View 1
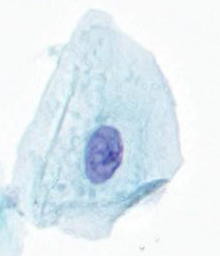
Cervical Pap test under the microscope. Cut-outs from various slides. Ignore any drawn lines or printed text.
{"finding": "intermediate squamous cell(s)", "category": "normal cellular component"}
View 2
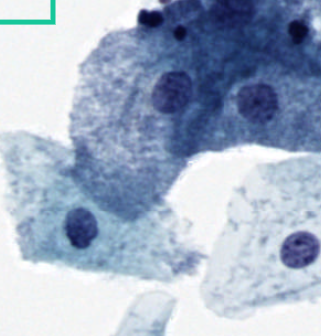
{"finding": "Gardnerella vaginalis", "category": "organism"}
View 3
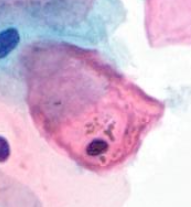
{"finding": "superficial squamous cell(s)", "category": "normal cellular component"}
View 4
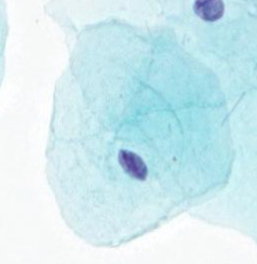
{"finding": "intermediate squamous cell(s)", "category": "normal cellular component"}
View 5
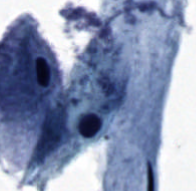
{"finding": "Gardnerella vaginalis", "category": "organism"}
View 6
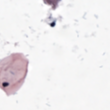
{"finding": "superficial squamous cell(s)", "category": "normal cellular component"}
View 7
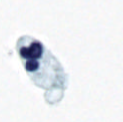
{"finding": "neutrophil(s)"}
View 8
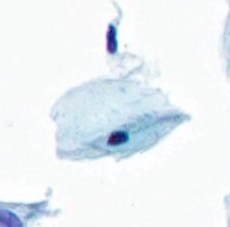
{"finding": "superficial squamous cell(s)", "category": "normal cellular component"}